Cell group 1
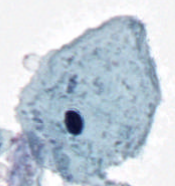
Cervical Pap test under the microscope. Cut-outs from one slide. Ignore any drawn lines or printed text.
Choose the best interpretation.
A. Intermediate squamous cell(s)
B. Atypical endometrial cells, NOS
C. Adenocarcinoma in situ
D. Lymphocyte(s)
A. Intermediate squamous cell(s)
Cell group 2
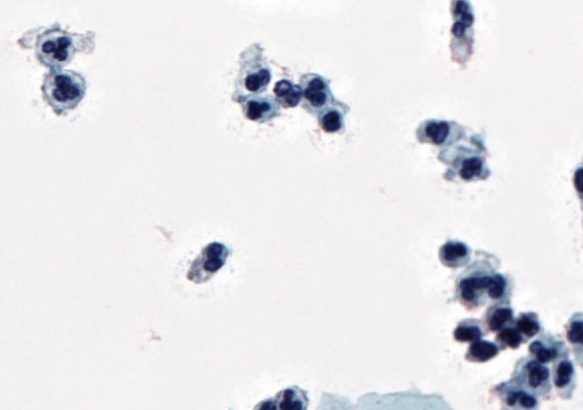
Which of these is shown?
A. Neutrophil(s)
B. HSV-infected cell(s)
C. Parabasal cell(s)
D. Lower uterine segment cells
A. Neutrophil(s)
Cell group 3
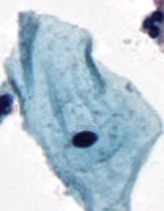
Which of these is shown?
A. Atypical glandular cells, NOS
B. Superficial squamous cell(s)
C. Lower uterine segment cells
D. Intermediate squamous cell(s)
D. Intermediate squamous cell(s)